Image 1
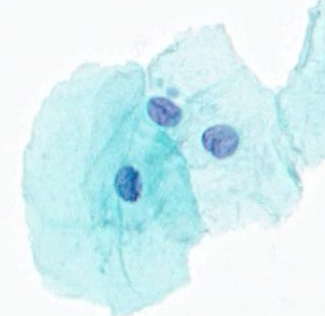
Cervical cytology, Papanicolaou stain.
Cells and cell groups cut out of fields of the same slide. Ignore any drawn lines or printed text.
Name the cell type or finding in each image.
Read as intermediate squamous cell(s).
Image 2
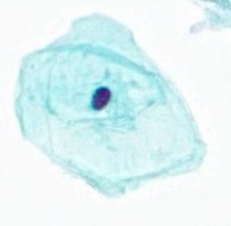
Superficial squamous cell(s). Category: normal cellular component.
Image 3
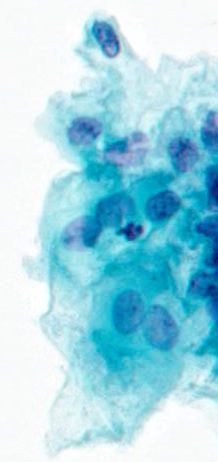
Intermediate squamous cell(s).
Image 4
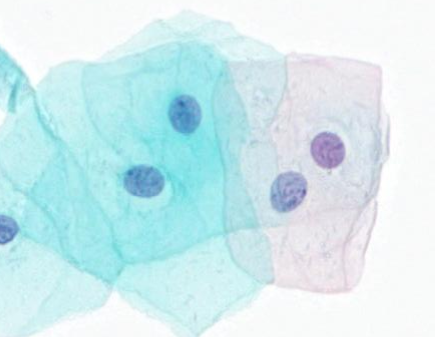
Interpretation: intermediate squamous cell(s).
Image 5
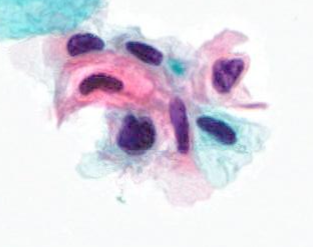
HSIL. Category: epithelial cell abnormality, squamous.
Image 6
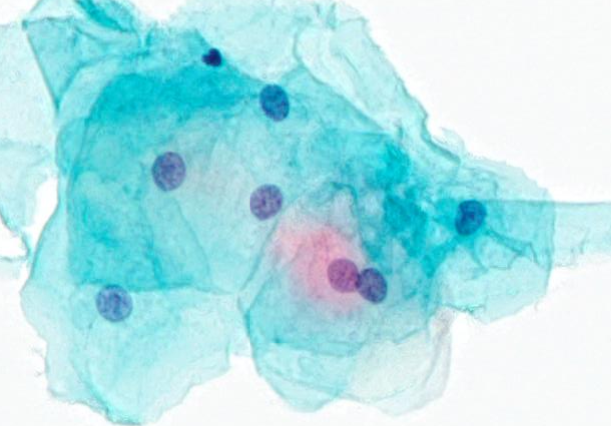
Read as intermediate squamous cell(s).
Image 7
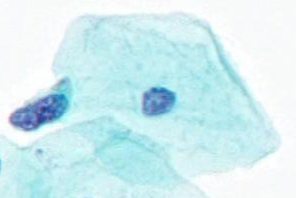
Intermediate squamous cell(s).
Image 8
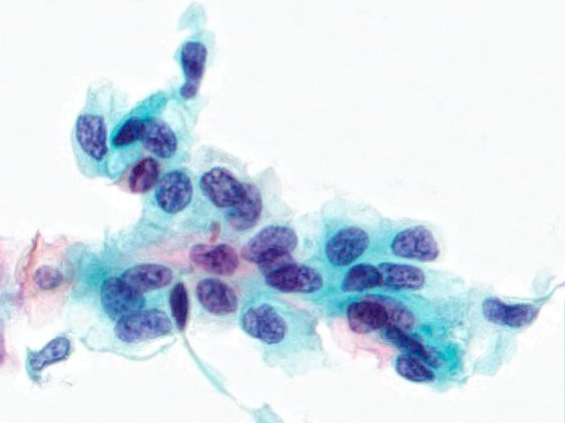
This shows HSIL.